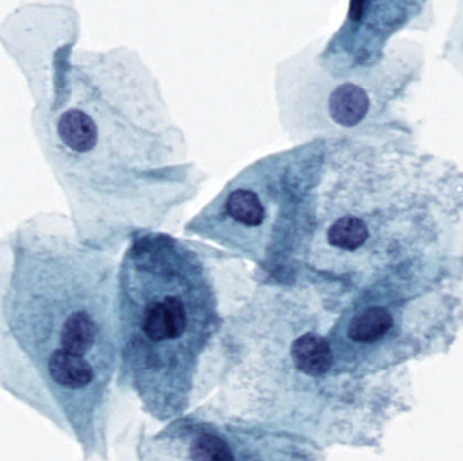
Cervical cytology, Papanicolaou stain.
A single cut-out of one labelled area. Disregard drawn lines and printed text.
Seen here: intermediate squamous cell(s) (category: normal cellular component).